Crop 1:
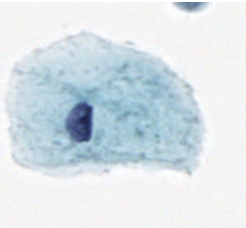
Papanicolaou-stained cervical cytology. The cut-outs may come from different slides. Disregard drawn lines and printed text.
Intermediate squamous cell(s). Category: normal cellular component.
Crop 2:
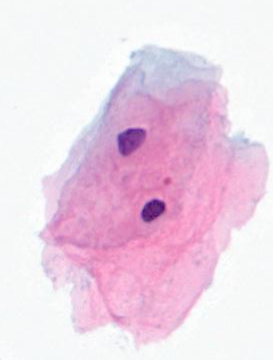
Interpretation: superficial squamous cell(s).
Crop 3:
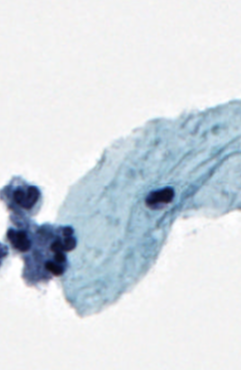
Superficial squamous cell(s).
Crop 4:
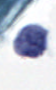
This shows lymphocyte(s).
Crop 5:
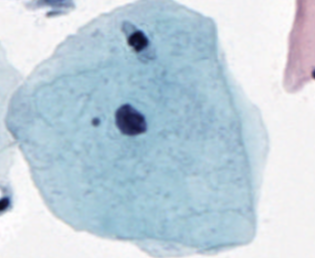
Seen here: intermediate squamous cell(s) (category: normal cellular component).
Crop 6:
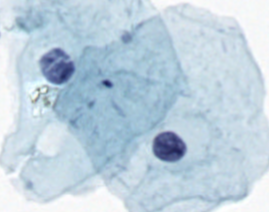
This shows intermediate squamous cell(s).
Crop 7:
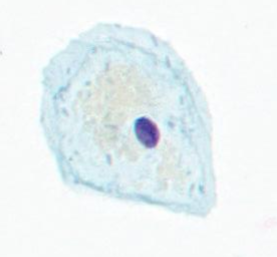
Superficial squamous cell(s).
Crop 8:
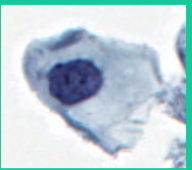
LSIL. Category: epithelial cell abnormality, squamous.